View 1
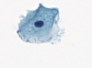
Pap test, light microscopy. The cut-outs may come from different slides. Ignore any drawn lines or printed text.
{"finding": "intermediate squamous cell(s)", "category": "normal cellular component"}
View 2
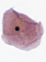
{"finding": "superficial squamous cell(s)", "category": "normal cellular component"}